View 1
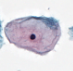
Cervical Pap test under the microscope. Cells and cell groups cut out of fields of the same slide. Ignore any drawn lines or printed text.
Finding: superficial squamous cell(s)
Category: normal cellular component
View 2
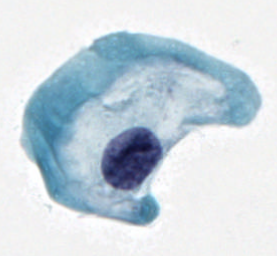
Finding: low-grade squamous intraepithelial lesion (LSIL)
Category: epithelial cell abnormality, squamous
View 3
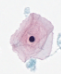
Finding: superficial squamous cell(s)
Category: normal cellular component
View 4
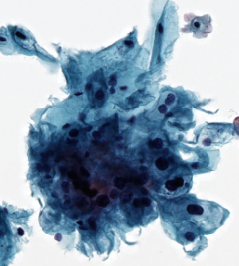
Finding: low-grade squamous intraepithelial lesion (LSIL)
Category: epithelial cell abnormality, squamous
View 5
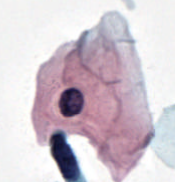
Finding: superficial squamous cell(s)
Category: normal cellular component
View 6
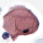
Finding: superficial squamous cell(s)
Category: normal cellular component